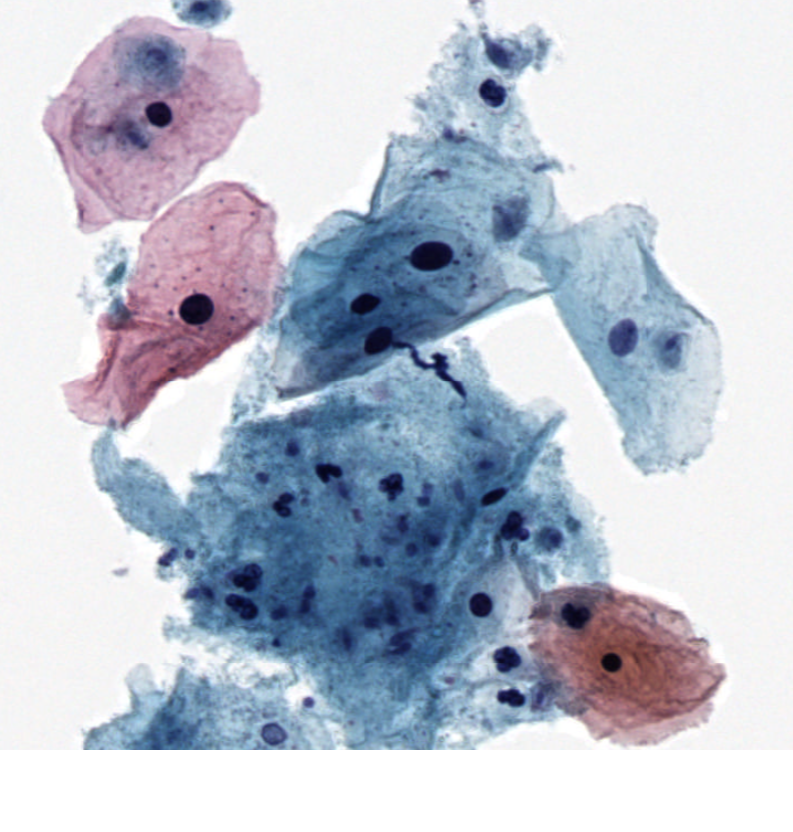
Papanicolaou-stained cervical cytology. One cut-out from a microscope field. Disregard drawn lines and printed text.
Read as Gardnerella vaginalis (shift in flora suggestive of bacterial vaginosis).